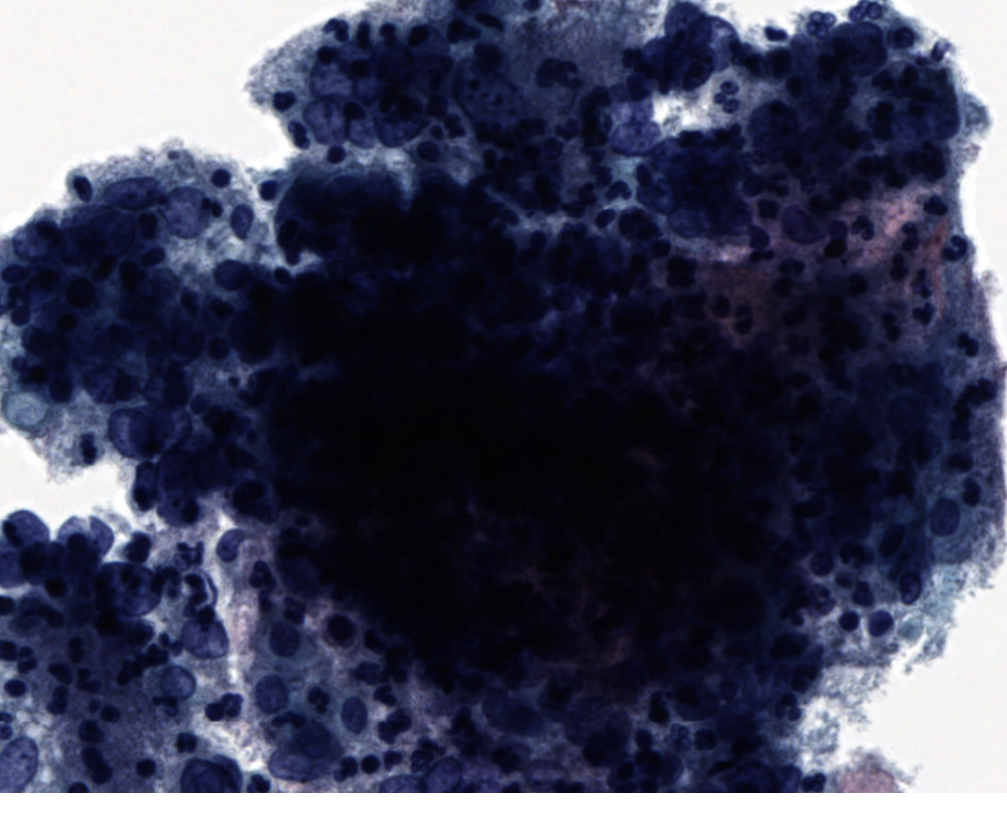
Papanicolaou-stained cervical cytology.
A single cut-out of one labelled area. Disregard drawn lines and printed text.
Read as endometrial cells.